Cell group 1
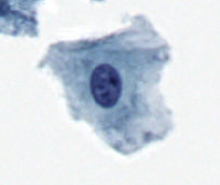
Pap test, light microscopy.
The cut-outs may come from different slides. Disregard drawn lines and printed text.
This shows intermediate squamous cell(s).
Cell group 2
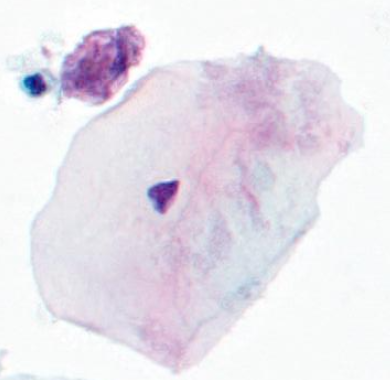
The finding here is superficial squamous cell(s).